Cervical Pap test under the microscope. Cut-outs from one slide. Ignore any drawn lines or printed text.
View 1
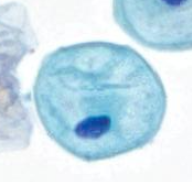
Interpretation: intermediate squamous cell(s).
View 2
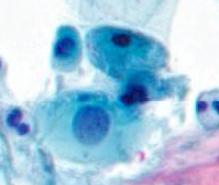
The finding here is parabasal cell(s).